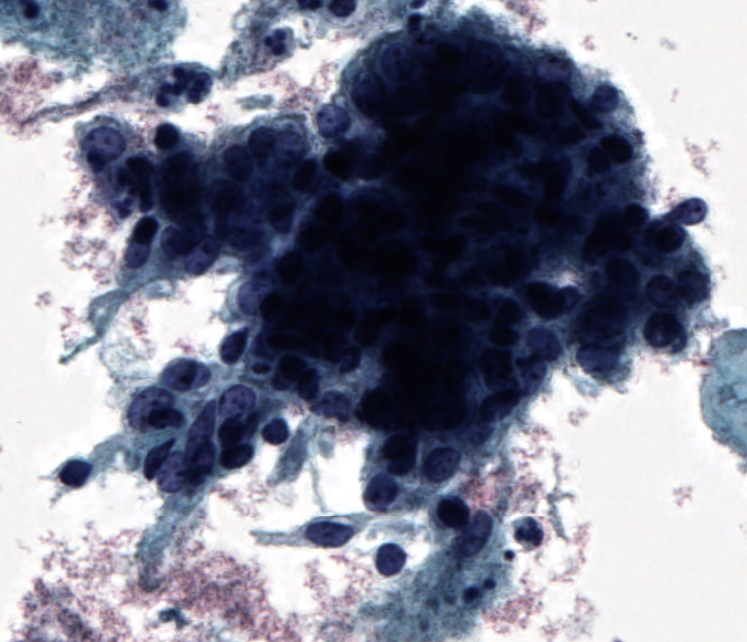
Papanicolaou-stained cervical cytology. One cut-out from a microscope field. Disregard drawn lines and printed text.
Finding: endometrial adenocarcinoma
Category: epithelial cell abnormality, glandular